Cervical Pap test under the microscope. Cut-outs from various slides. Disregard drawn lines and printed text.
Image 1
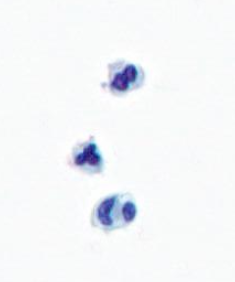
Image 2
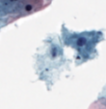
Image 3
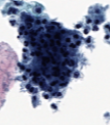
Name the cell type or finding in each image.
Image 1: neutrophil(s)
Image 2: Trichomonas vaginalis
Image 3: neutrophil(s)